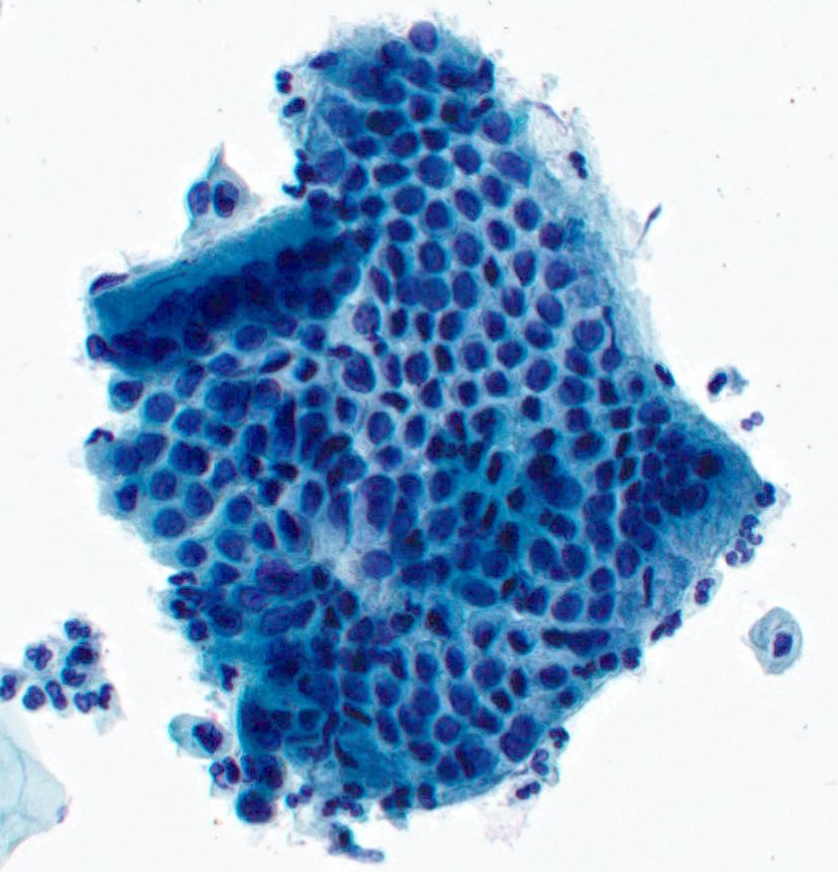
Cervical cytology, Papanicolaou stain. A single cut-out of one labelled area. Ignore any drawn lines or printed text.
Finding: endocervical cell(s)
Category: normal cellular component